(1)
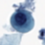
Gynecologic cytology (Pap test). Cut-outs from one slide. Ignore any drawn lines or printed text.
This shows HSIL.
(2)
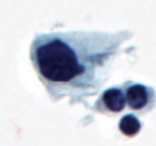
This shows HSIL.
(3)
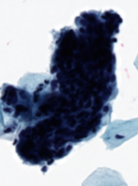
This shows endocervical cell(s).
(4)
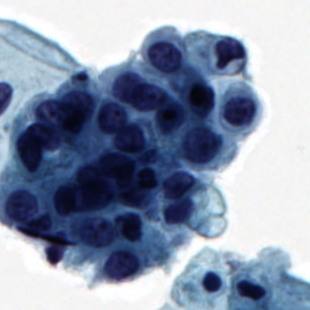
Parabasal cell(s). Category: normal cellular component.
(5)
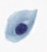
The finding here is low-grade squamous intraepithelial lesion (LSIL).
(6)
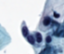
This shows atypical squamous cells, cannot exclude HSIL (ASC-H).